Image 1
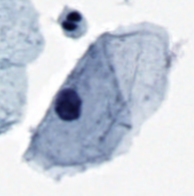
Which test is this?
Gynecologic cytology (Pap test).
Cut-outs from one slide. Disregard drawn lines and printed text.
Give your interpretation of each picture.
This shows superficial squamous cell(s).
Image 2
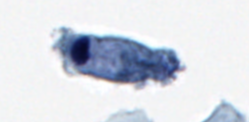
This shows endocervical glandular cell(s).
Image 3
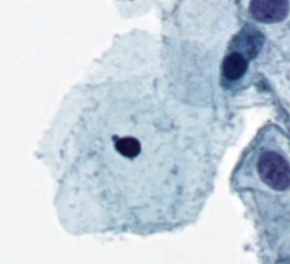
Interpretation: superficial squamous cell(s).
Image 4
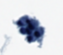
Read as endocervical glandular cell(s).